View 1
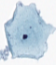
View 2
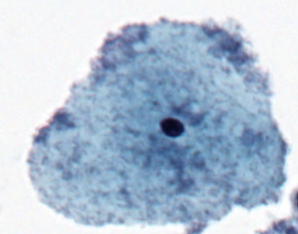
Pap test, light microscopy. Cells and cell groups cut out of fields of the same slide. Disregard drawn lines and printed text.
View 1: superficial squamous cell(s)
View 2: shift in flora suggestive of bacterial vaginosis